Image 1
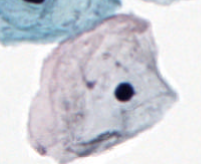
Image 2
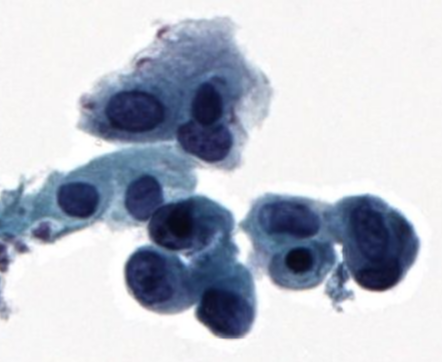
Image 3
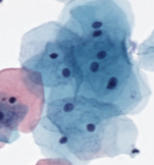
Cervical Pap test under the microscope.
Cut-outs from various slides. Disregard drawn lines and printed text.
Image 1: superficial squamous cell(s)
Image 2: high-grade squamous intraepithelial lesion (HSIL)
Image 3: intermediate squamous cell(s)